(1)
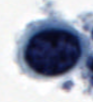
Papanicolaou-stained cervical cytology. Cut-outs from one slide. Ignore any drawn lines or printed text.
Seen here: ASC-H (category: epithelial cell abnormality, squamous).
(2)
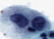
This shows ASC-H.
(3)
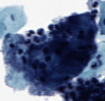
Interpretation: shift in flora suggestive of bacterial vaginosis.
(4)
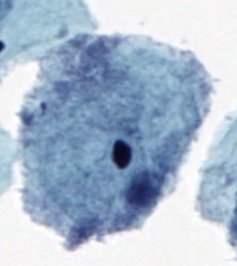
Seen here: shift in flora suggestive of bacterial vaginosis (category: organism).
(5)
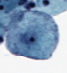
Shift in flora suggestive of bacterial vaginosis.
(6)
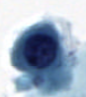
Interpretation: basal cell(s).
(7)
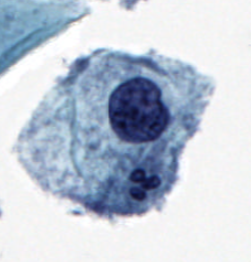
Seen here: ASC-US (category: epithelial cell abnormality, squamous).
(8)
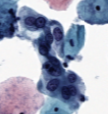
Interpretation: squamous cell(s) with repair.